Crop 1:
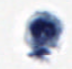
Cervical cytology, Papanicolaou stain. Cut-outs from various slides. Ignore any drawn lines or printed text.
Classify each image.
Read as polymorphonuclear neutrophil(s).
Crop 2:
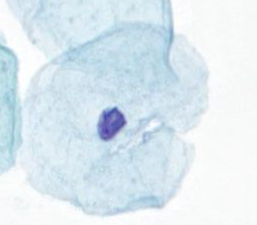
The finding here is intermediate squamous cell(s).
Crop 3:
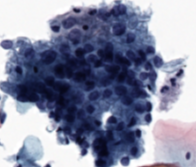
Seen here: endocervical cell(s) (category: normal cellular component).
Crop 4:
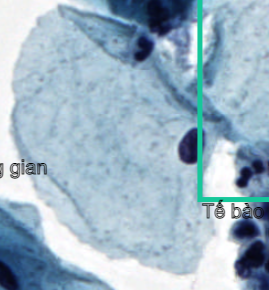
Read as intermediate squamous cell(s).
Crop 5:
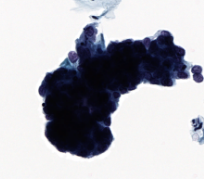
High-grade squamous intraepithelial lesion (HSIL).
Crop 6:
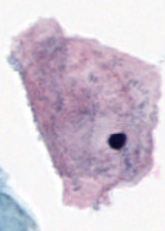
The finding here is superficial squamous cell(s).